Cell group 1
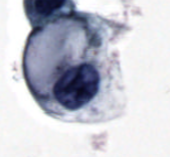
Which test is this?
Papanicolaou-stained cervical cytology.
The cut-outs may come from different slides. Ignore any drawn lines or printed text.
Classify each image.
Read as atypical glandular cells, not otherwise specified (AGC-NOS).
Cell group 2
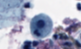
Read as squamous metaplasia.
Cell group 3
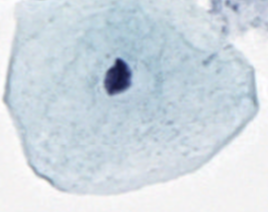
Seen here: superficial squamous cell(s) (category: normal cellular component).
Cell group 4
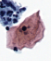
Interpretation: superficial squamous cell(s).
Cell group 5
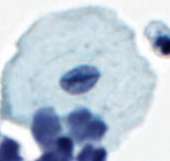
Intermediate squamous cell(s).